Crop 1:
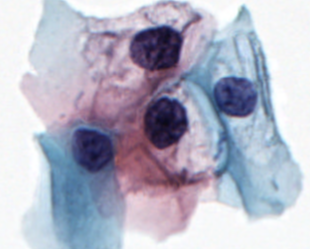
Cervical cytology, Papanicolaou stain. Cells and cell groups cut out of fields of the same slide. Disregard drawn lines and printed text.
Read as ASC-US.
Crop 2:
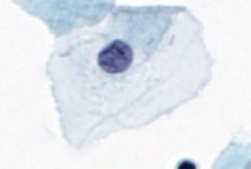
Seen here: intermediate squamous cell(s) (category: normal cellular component).